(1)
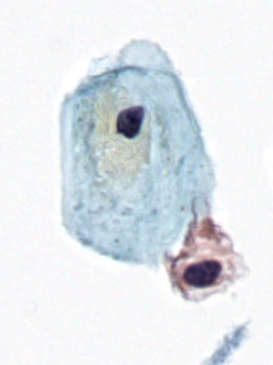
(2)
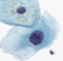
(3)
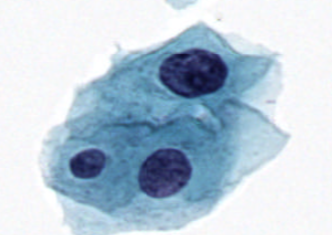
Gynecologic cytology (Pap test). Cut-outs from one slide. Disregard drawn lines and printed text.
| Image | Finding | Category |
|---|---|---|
| 1 | intermediate squamous cell(s) | normal cellular component |
| 2 | LSIL | epithelial cell abnormality, squamous |
| 3 | ASC-US | epithelial cell abnormality, squamous |